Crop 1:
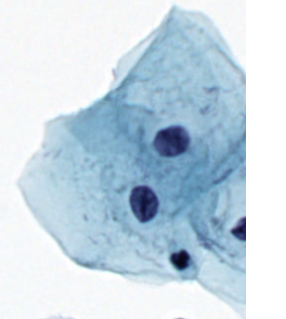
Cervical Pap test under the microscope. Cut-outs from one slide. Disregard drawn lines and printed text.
Finding: intermediate squamous cell(s)
Category: normal cellular component
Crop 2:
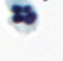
Finding: polymorphonuclear neutrophil(s)
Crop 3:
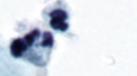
Finding: polymorphonuclear neutrophil(s)
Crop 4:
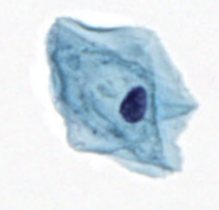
Finding: intermediate squamous cell(s)
Category: normal cellular component
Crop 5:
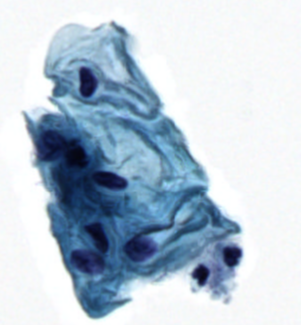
Finding: intermediate squamous cell(s)
Category: normal cellular component